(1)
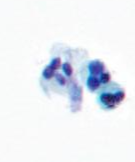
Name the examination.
Gynecologic cytology (Pap test).
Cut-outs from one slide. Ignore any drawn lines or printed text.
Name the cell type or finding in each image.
Neutrophil(s).
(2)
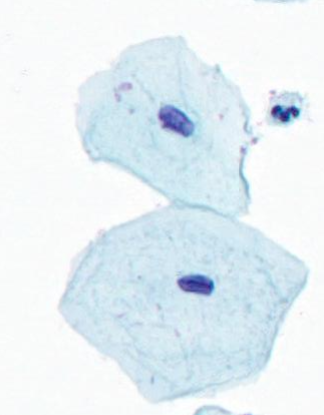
Interpretation: intermediate squamous cell(s).
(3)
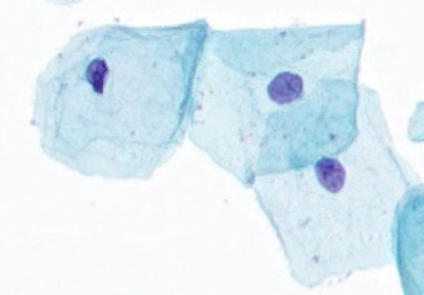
The finding here is intermediate squamous cell(s).
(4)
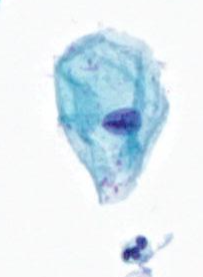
The finding here is intermediate squamous cell(s).
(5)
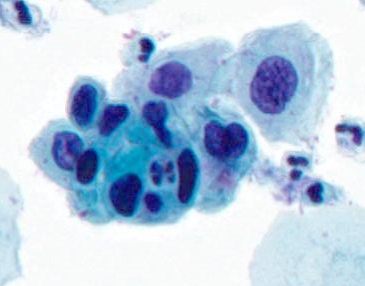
The finding here is HSIL.
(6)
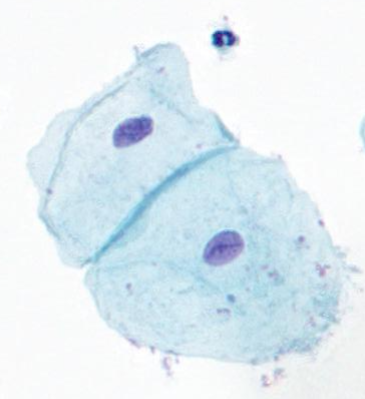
The finding here is intermediate squamous cell(s).
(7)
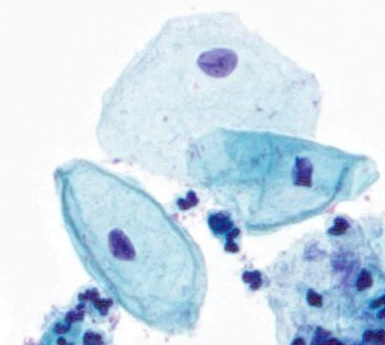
This shows intermediate squamous cell(s).
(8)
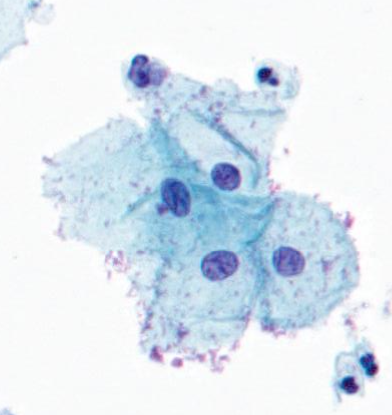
Seen here: intermediate squamous cell(s) (category: normal cellular component).